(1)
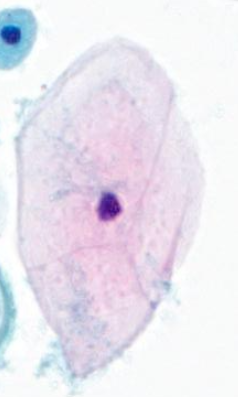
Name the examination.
Cervical Pap test under the microscope.
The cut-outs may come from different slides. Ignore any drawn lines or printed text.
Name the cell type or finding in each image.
Read as superficial squamous cell(s).
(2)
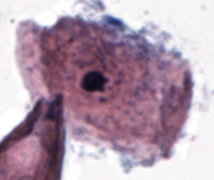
Superficial squamous cell(s). Category: normal cellular component.